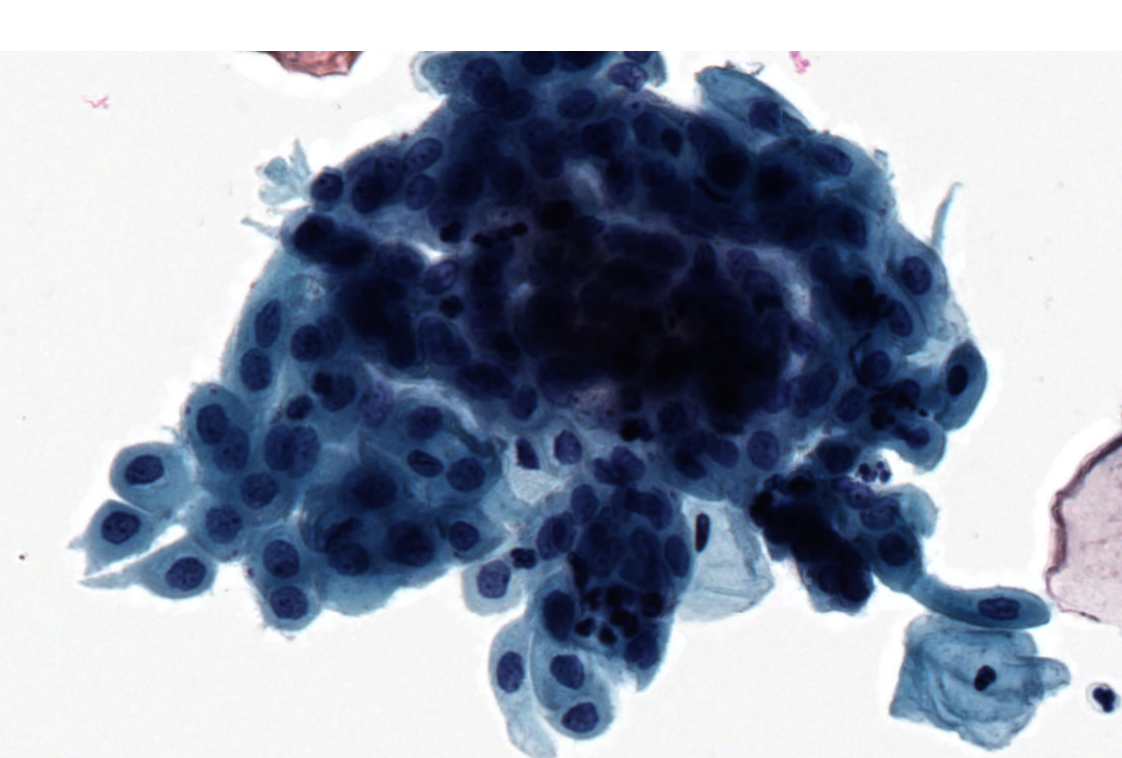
Pap test, light microscopy.
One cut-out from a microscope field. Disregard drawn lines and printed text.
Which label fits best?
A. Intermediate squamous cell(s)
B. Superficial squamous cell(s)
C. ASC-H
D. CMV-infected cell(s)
C. ASC-H